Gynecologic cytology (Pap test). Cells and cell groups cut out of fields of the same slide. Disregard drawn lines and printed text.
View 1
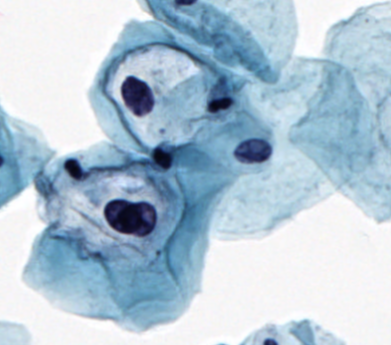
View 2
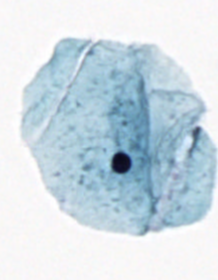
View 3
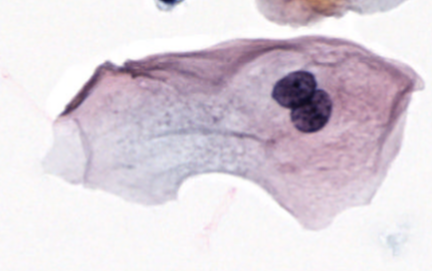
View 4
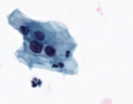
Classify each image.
View 1: low-grade squamous intraepithelial lesion (LSIL)
View 2: superficial squamous cell(s)
View 3: atypical squamous cells of undetermined significance (ASC-US)
View 4: low-grade squamous intraepithelial lesion (LSIL)